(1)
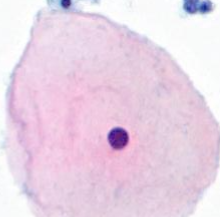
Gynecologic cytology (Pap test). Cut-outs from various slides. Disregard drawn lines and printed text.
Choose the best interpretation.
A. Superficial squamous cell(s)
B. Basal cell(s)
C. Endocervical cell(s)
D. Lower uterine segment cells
A. Superficial squamous cell(s)
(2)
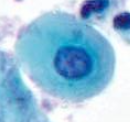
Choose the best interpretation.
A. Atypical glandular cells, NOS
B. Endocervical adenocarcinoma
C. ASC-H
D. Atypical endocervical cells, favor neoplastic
C. ASC-H